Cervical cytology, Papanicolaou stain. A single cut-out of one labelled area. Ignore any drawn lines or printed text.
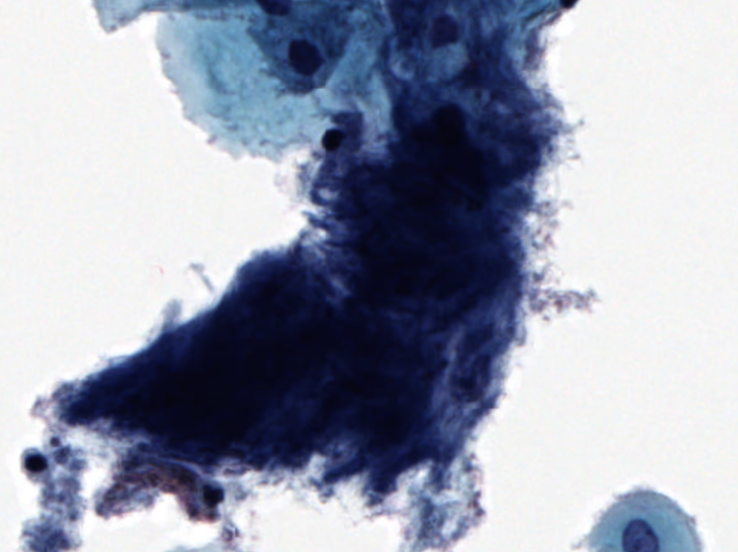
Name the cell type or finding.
Gardnerella vaginalis. Category: organism.